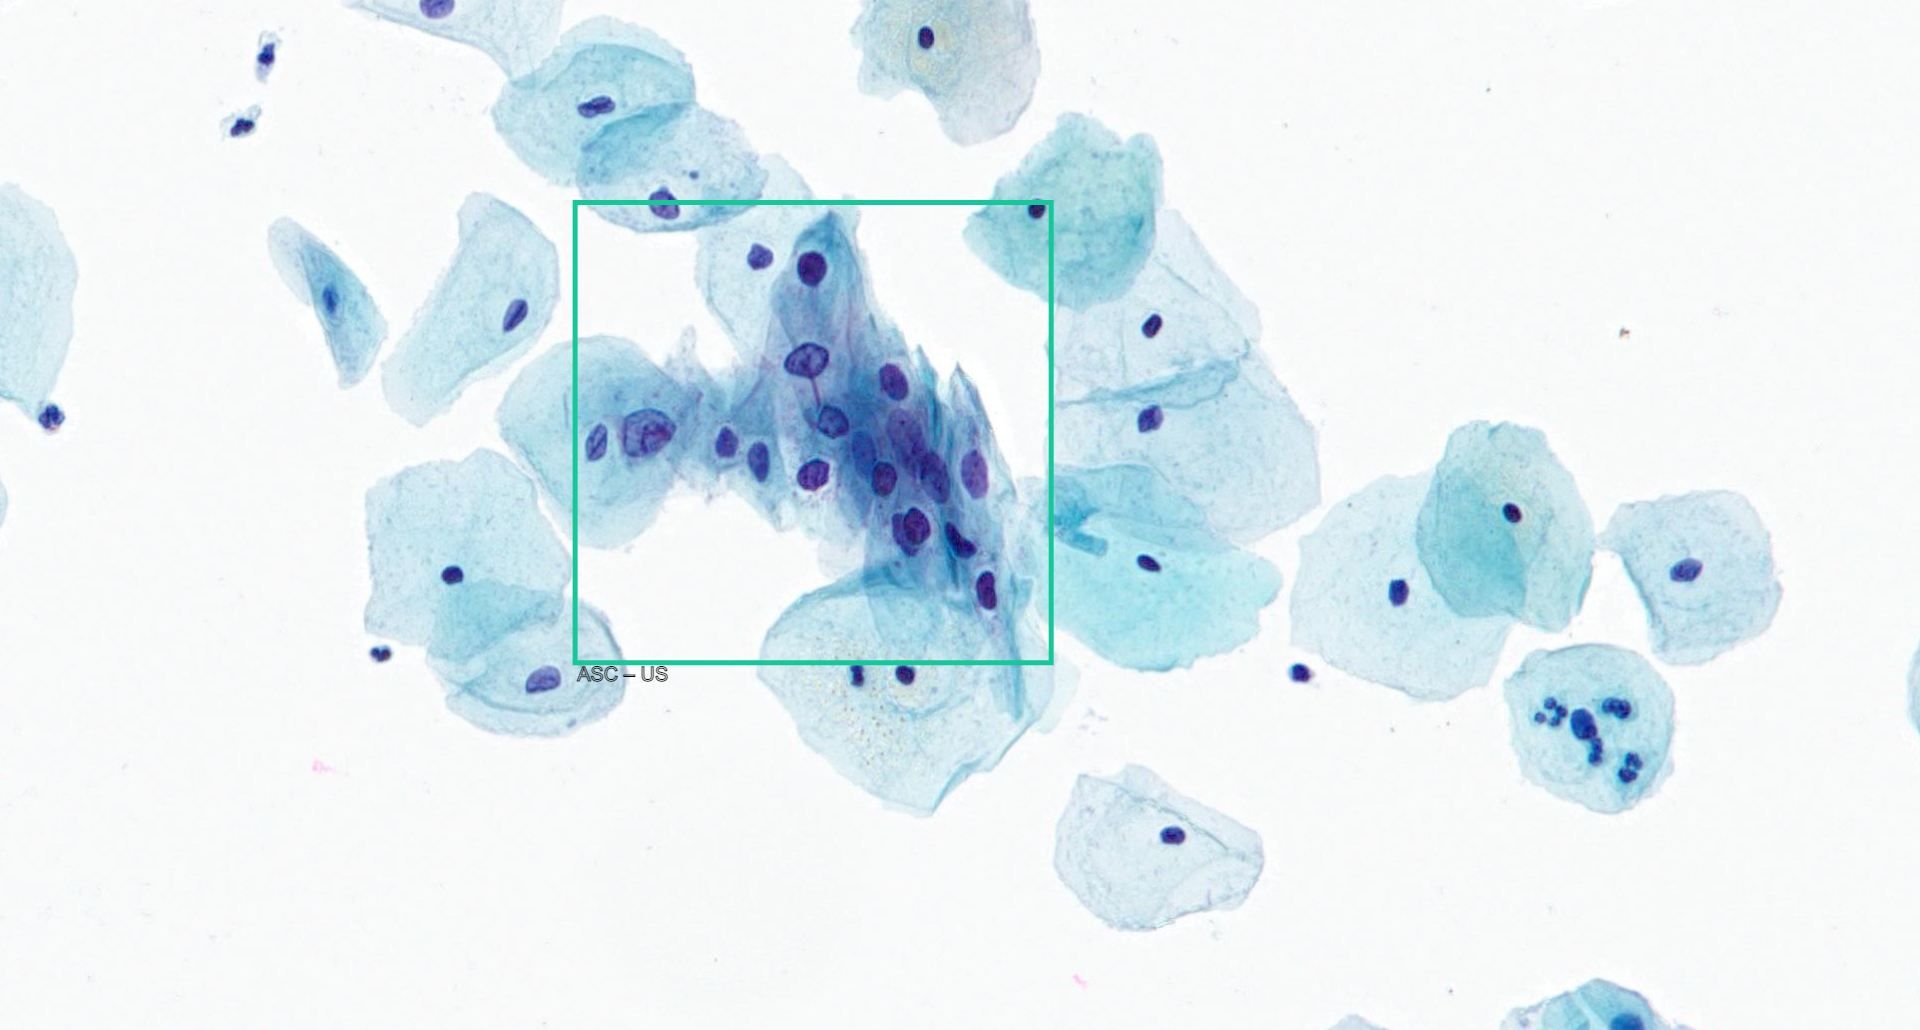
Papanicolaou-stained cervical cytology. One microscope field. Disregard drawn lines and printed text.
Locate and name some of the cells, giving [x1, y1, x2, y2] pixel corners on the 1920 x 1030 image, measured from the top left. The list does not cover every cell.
1. Polymorphonuclear neutrophil(s): [187, 33, 316, 171]
2. Atypical squamous cells of undetermined significance (ASC-US): [575, 203, 1051, 663]
3. Superficial squamous cell(s): [1024, 742, 1290, 956]
4. Superficial squamous cell(s): [1354, 392, 1645, 661]